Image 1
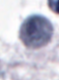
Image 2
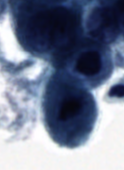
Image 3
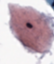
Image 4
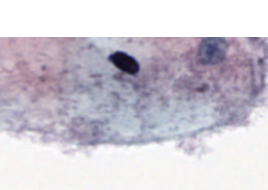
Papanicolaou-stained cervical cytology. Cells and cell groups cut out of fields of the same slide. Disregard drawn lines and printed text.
Image 1: Trichomonas vaginalis
Image 2: parabasal cell(s)
Image 3: superficial squamous cell(s)
Image 4: superficial squamous cell(s)